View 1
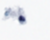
Papanicolaou-stained cervical cytology.
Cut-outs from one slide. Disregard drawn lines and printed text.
Finding: neutrophil(s)
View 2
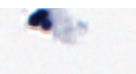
Finding: neutrophil(s)
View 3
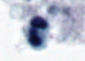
Finding: neutrophil(s)